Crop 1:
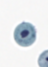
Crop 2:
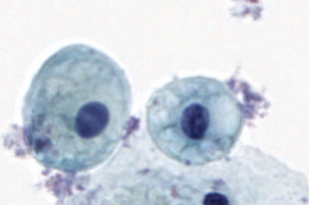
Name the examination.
Cervical Pap test under the microscope.
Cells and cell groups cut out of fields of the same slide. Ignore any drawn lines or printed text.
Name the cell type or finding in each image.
Crop 1: parabasal cell(s)
Crop 2: parabasal cell(s)